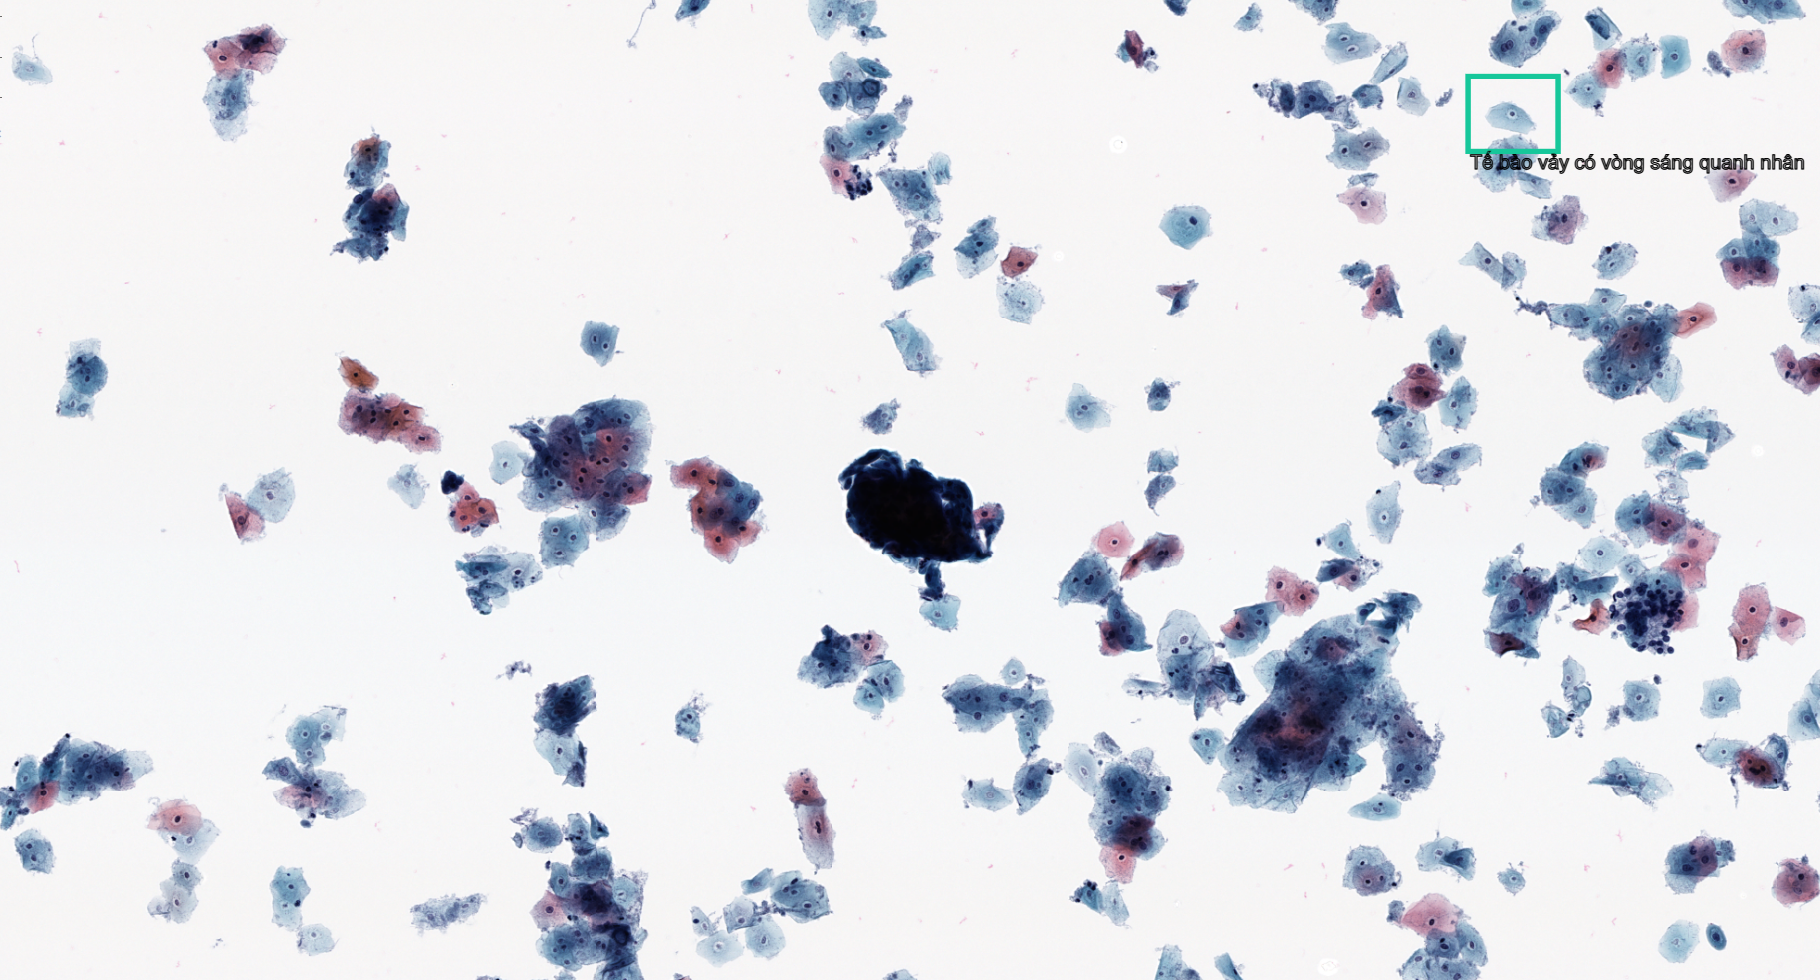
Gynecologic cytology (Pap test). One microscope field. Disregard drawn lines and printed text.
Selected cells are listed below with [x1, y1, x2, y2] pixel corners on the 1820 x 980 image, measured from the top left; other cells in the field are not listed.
1. Squamous cell(s) with a perinuclear halo: [536, 280, 666, 404]
2. Squamous cell(s) with a perinuclear halo: [1025, 361, 1143, 460]
3. Squamous cell(s) with a perinuclear halo: [1327, 458, 1445, 571]
4. Squamous cell(s) with a perinuclear halo: [1468, 76, 1558, 151]